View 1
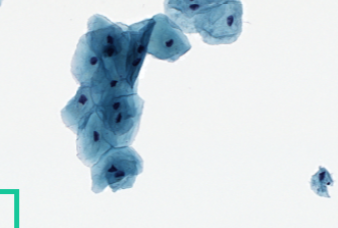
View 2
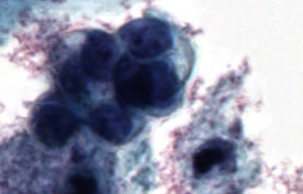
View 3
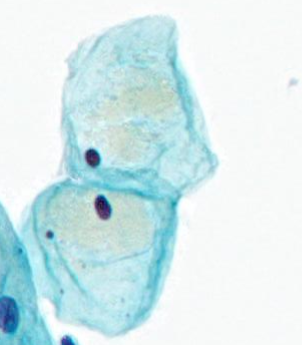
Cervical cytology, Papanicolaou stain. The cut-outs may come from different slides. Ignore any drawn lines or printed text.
View 1: intermediate squamous cell(s)
View 2: endocervical adenocarcinoma
View 3: superficial squamous cell(s)